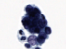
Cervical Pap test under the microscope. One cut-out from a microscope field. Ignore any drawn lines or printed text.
Finding: atypical squamous cells, cannot exclude HSIL (ASC-H)
Category: epithelial cell abnormality, squamous